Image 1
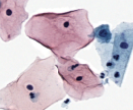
Pap test, light microscopy.
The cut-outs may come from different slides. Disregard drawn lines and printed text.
Read as superficial squamous cell(s).
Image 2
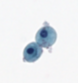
The finding here is parabasal cell(s).
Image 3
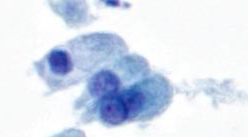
Seen here: endocervical glandular cell(s) (category: normal cellular component).
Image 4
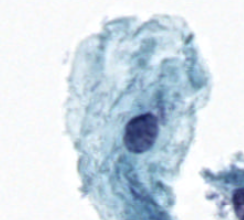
Intermediate squamous cell(s).